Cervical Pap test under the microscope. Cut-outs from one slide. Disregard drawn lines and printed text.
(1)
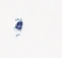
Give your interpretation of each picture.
Read as polymorphonuclear neutrophil(s).
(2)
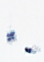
This shows polymorphonuclear neutrophil(s).
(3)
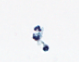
Interpretation: polymorphonuclear neutrophil(s).
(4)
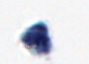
Read as polymorphonuclear neutrophil(s).